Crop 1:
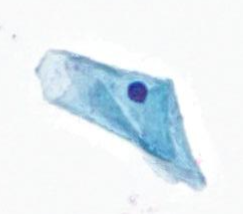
Pap test, light microscopy.
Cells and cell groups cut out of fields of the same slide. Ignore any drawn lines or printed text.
Read as superficial squamous cell(s).
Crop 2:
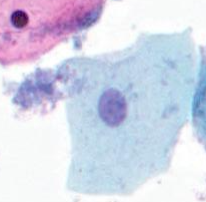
Shift in flora suggestive of bacterial vaginosis. Category: organism.
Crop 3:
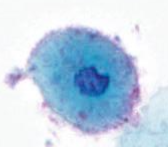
Parabasal cell(s).
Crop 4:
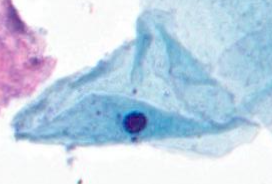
This shows superficial squamous cell(s).
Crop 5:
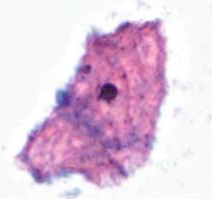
Seen here: superficial squamous cell(s) (category: normal cellular component).